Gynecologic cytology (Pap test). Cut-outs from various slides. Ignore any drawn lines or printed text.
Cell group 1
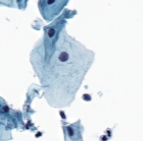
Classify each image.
Intermediate squamous cell(s).
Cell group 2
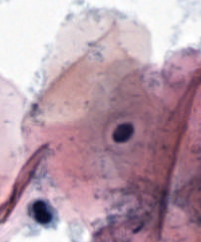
Interpretation: squamous cell(s) with a perinuclear halo.
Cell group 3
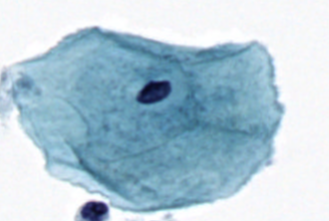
Read as intermediate squamous cell(s).
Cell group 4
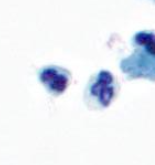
Read as polymorphonuclear neutrophil(s).